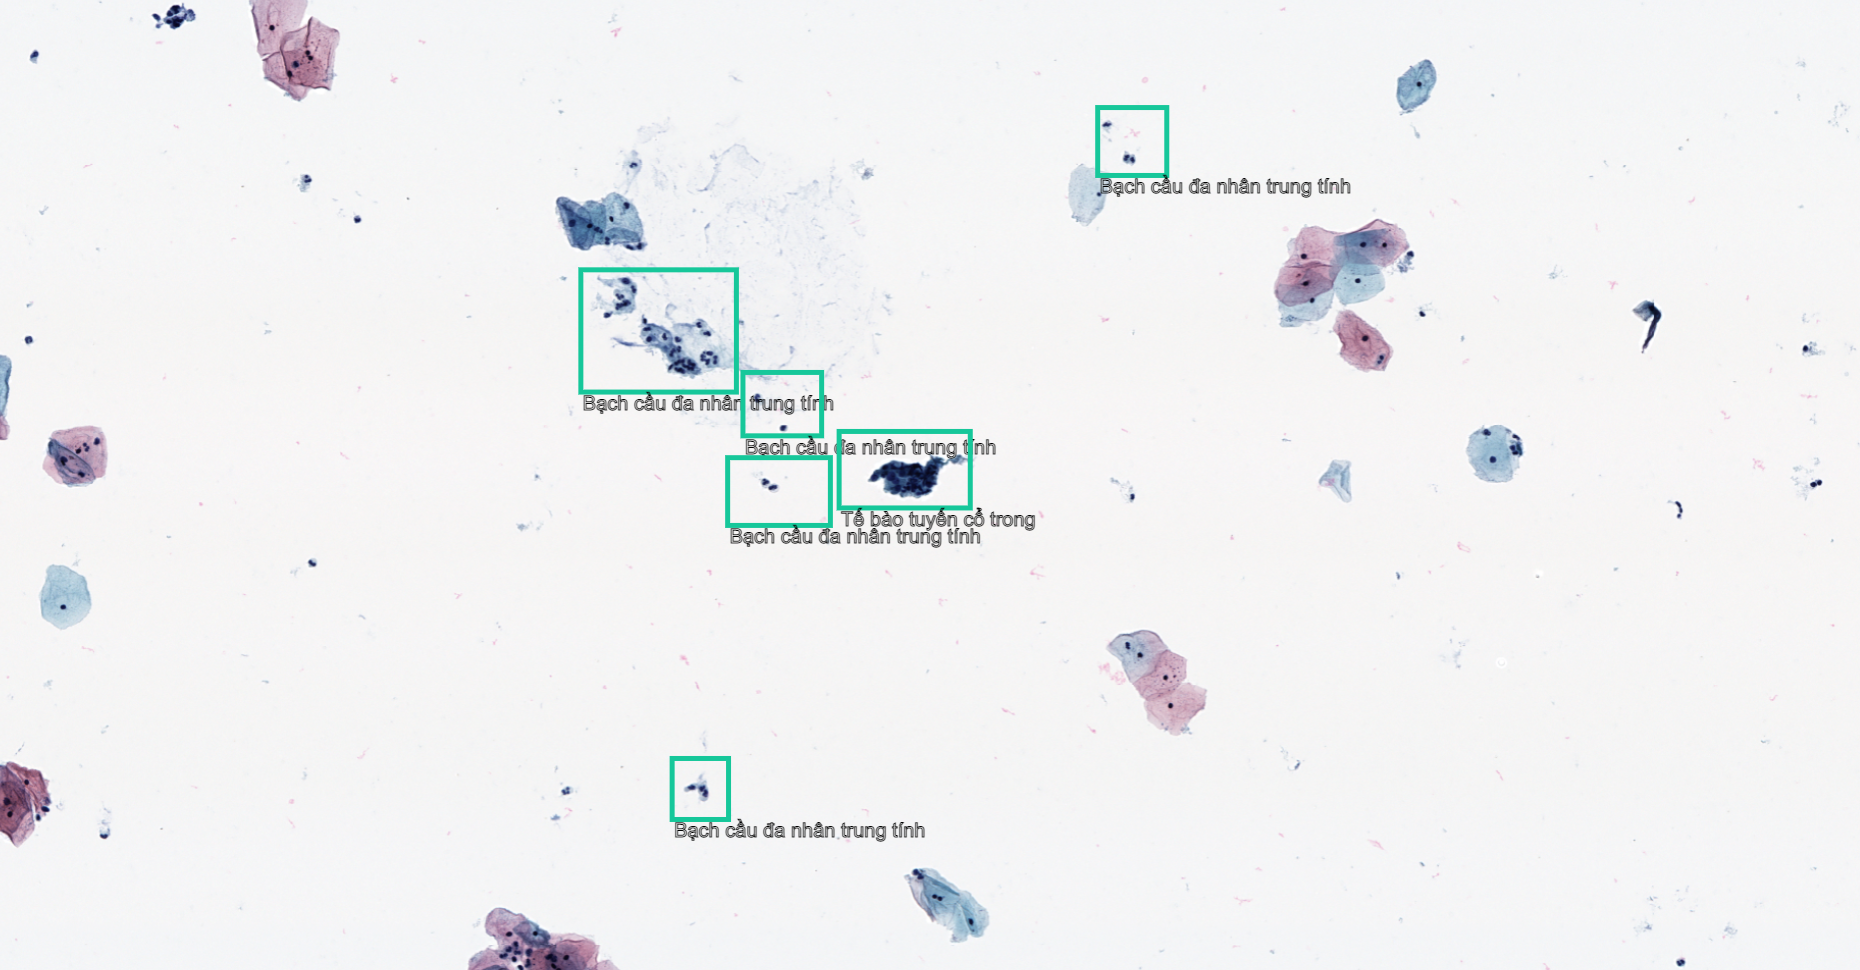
Pap test, light microscopy.
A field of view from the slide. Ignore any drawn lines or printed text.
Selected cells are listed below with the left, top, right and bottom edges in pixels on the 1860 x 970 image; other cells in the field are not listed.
1. Polymorphonuclear neutrophil(s): left=293, top=165, right=380, bottom=246
2. Polymorphonuclear neutrophil(s): left=527, top=761, right=605, bottom=829
3. Polymorphonuclear neutrophil(s): left=581, top=270, right=736, bottom=392
4. Polymorphonuclear neutrophil(s): left=672, top=758, right=729, bottom=819
5. Polymorphonuclear neutrophil(s): left=728, top=458, right=830, bottom=525
6. Polymorphonuclear neutrophil(s): left=743, top=372, right=822, bottom=436
7. Endocervical cell(s): left=839, top=431, right=970, bottom=508
8. Polymorphonuclear neutrophil(s): left=1098, top=108, right=1167, bottom=175